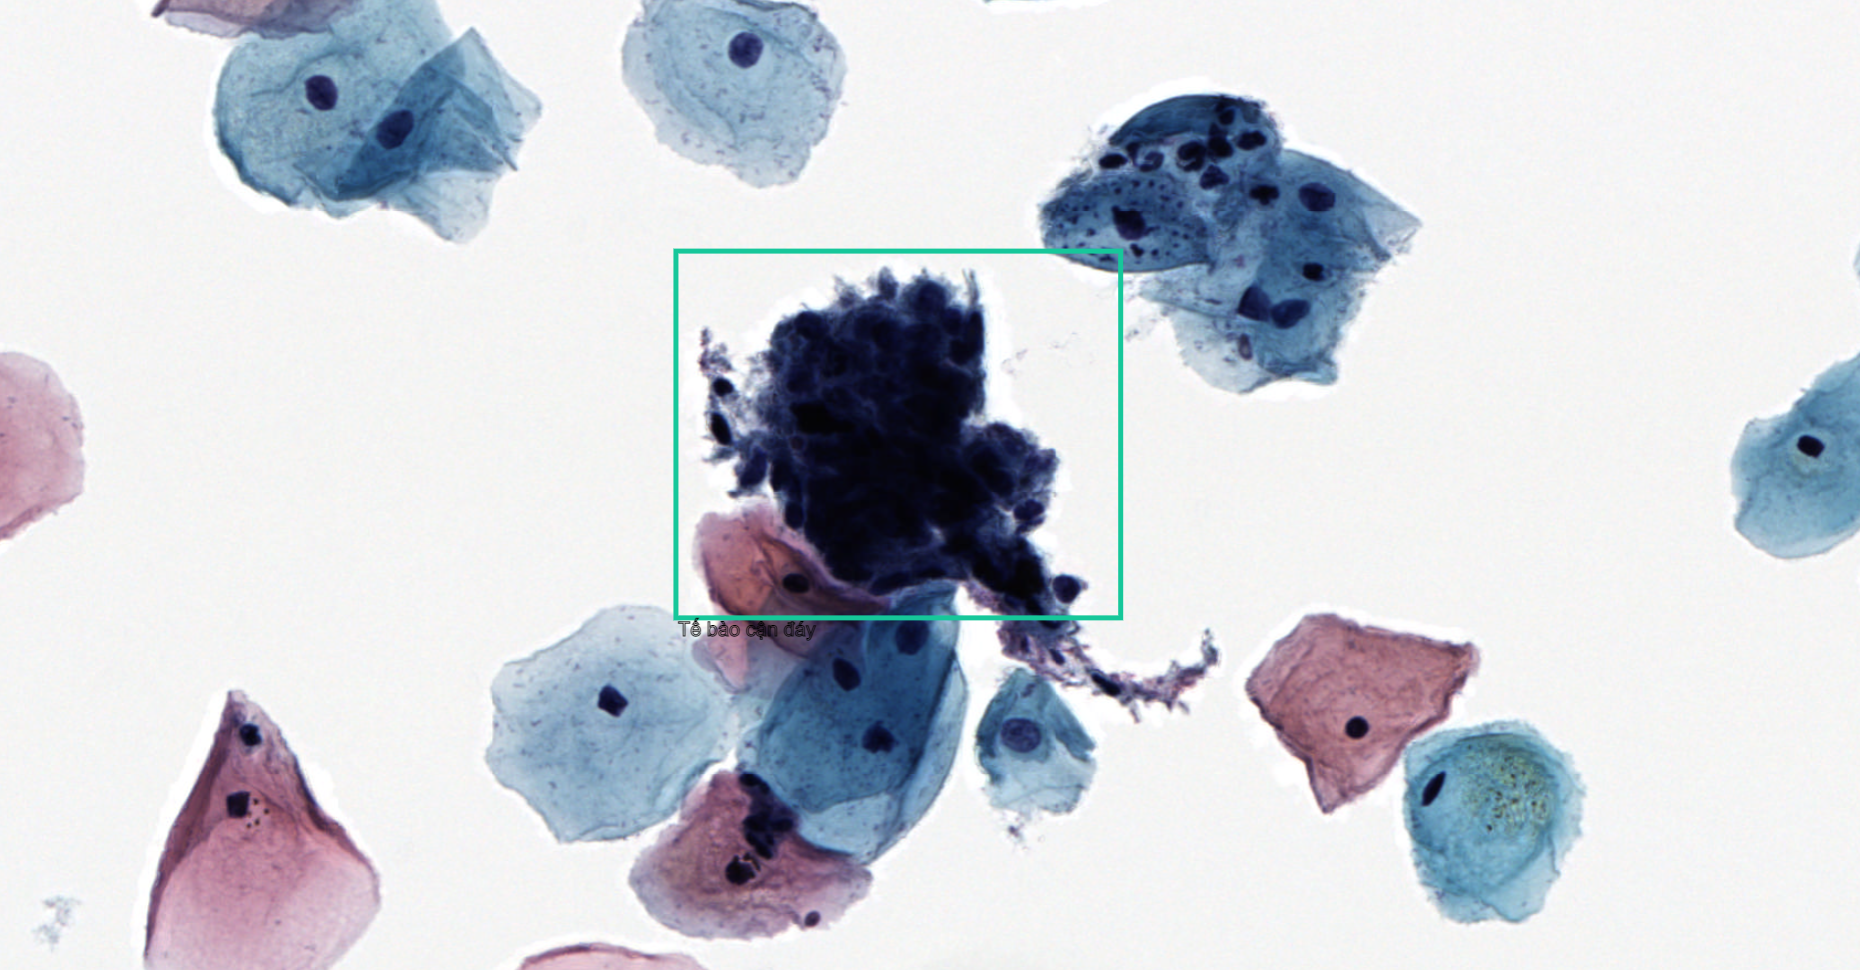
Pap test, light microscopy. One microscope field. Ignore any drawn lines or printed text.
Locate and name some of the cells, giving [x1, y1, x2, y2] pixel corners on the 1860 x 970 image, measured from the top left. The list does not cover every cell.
- [166, 21, 621, 285]: intermediate squamous cell(s)
- [676, 251, 1121, 618]: endocervical cell(s)